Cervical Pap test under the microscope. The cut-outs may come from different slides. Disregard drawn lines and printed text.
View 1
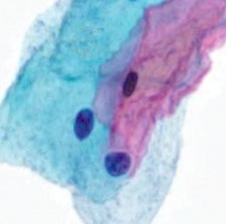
Read as superficial squamous cell(s).
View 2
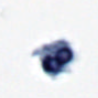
Neutrophil(s).
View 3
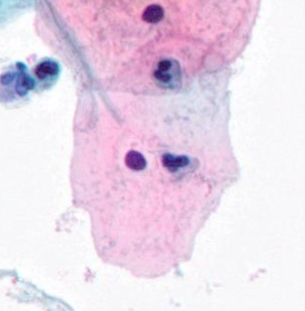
Read as superficial squamous cell(s).
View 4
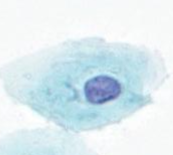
The finding here is intermediate squamous cell(s).
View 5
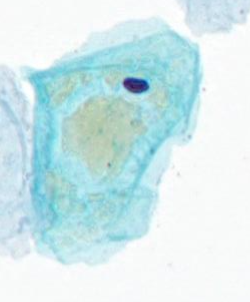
Superficial squamous cell(s).
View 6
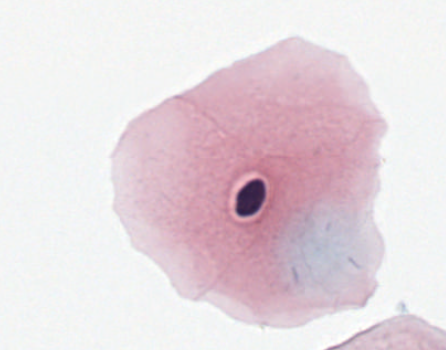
Interpretation: superficial squamous cell(s).
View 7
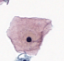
Superficial squamous cell(s).
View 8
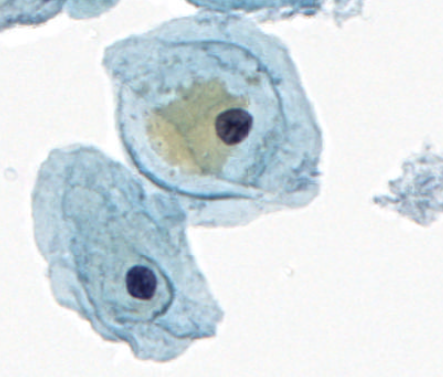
This shows intermediate squamous cell(s).